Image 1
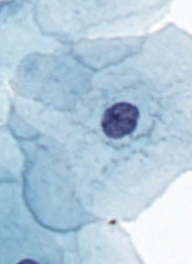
Papanicolaou-stained cervical cytology.
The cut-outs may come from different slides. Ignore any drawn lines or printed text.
{"finding": "intermediate squamous cell(s)", "category": "normal cellular component"}
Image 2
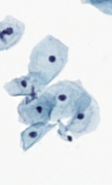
{"finding": "superficial squamous cell(s)", "category": "normal cellular component"}
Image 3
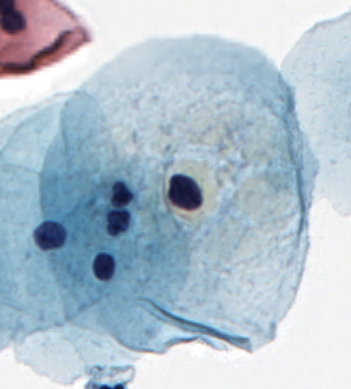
{"finding": "superficial squamous cell(s)", "category": "normal cellular component"}